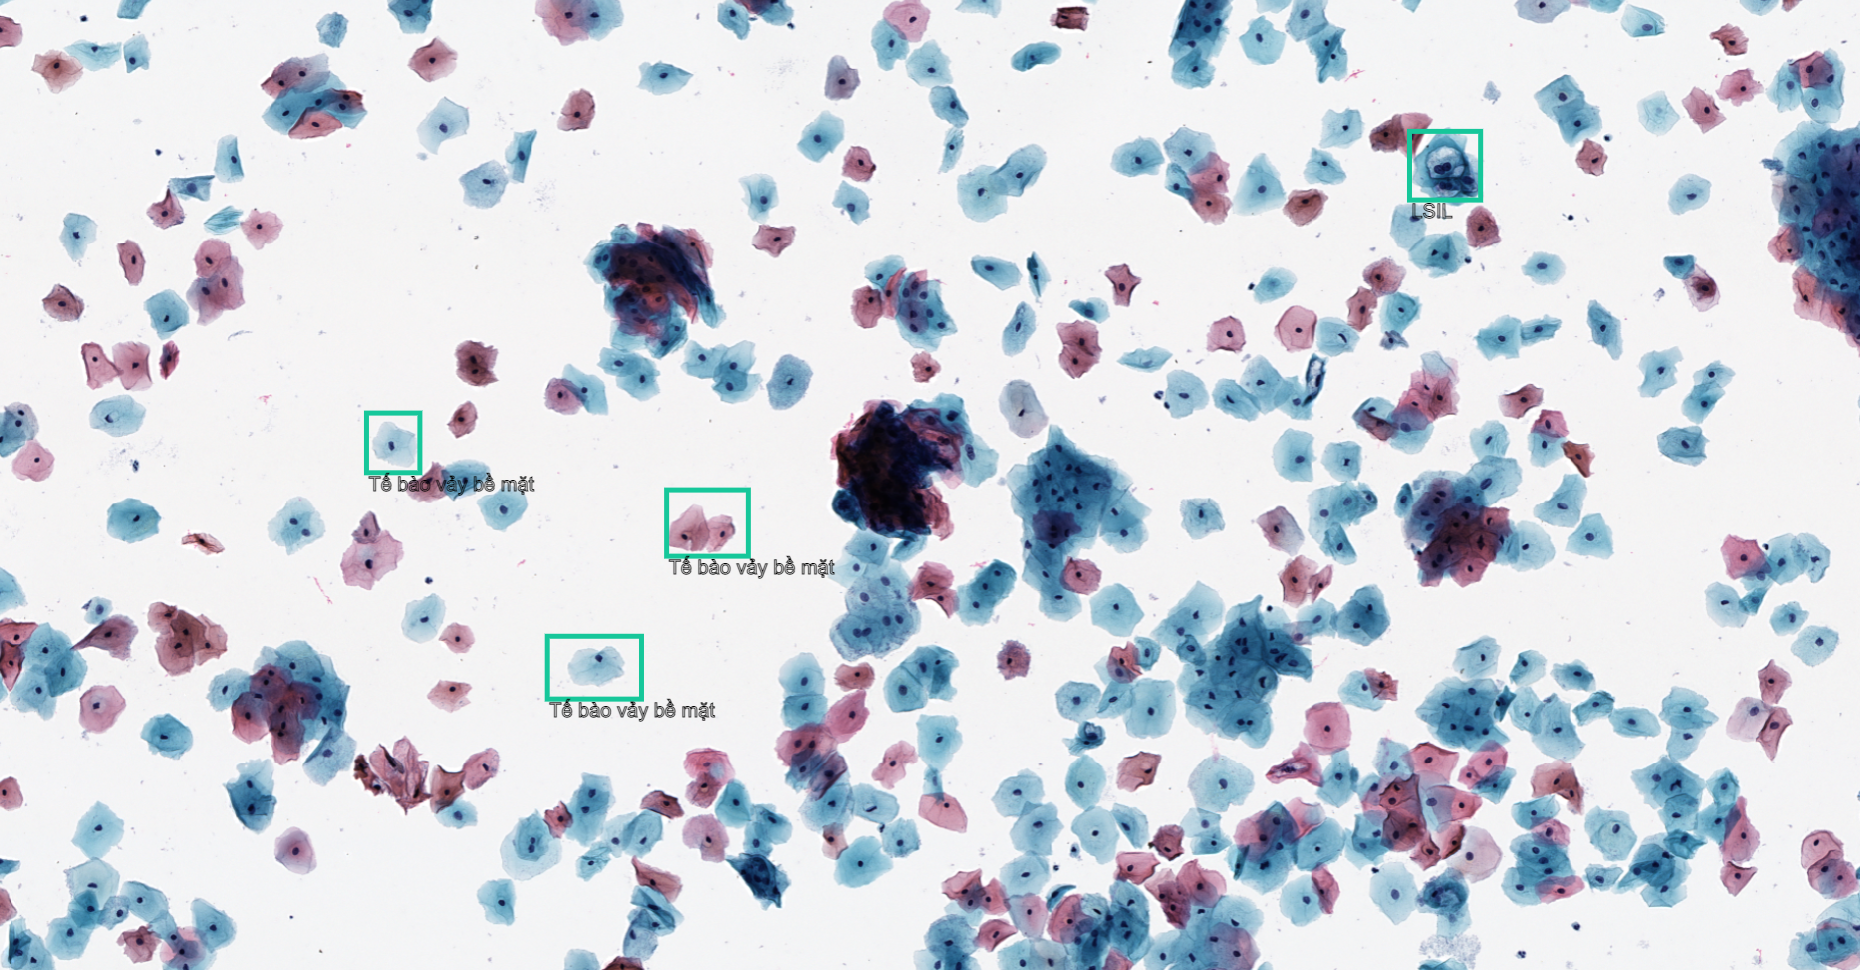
Cervical cytology, Papanicolaou stain.
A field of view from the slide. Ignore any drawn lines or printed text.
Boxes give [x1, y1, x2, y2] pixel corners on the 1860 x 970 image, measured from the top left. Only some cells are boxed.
1. Superficial squamous cell(s): [366, 413, 420, 473]
2. Superficial squamous cell(s): [547, 636, 641, 699]
3. Superficial squamous cell(s): [667, 490, 748, 556]